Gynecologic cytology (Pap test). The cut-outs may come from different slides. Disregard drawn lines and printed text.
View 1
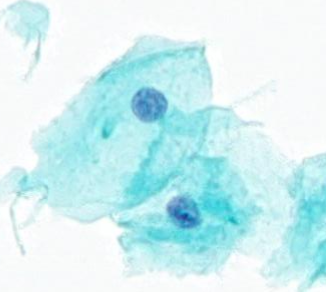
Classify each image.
Seen here: intermediate squamous cell(s) (category: normal cellular component).
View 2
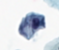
Read as LSIL.
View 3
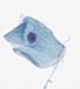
Read as intermediate squamous cell(s).
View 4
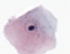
This shows superficial squamous cell(s).
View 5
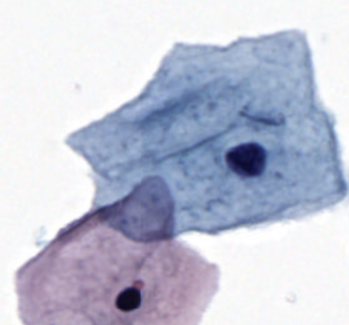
Seen here: intermediate squamous cell(s) (category: normal cellular component).